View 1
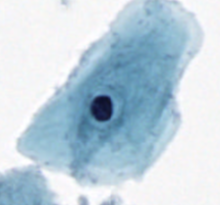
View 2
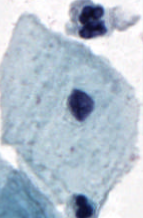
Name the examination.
Cervical cytology, Papanicolaou stain.
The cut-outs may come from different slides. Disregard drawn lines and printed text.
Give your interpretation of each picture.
View 1: superficial squamous cell(s)
View 2: intermediate squamous cell(s)